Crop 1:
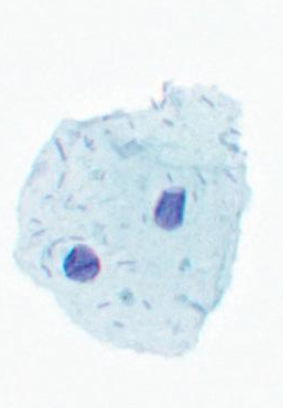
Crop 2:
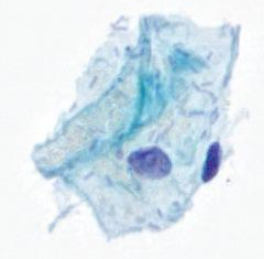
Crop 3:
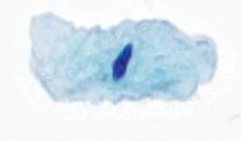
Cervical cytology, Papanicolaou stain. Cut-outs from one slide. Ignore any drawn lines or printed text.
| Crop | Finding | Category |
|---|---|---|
| 1 | intermediate squamous cell(s) | normal cellular component |
| 2 | intermediate squamous cell(s) | normal cellular component |
| 3 | superficial squamous cell(s) | normal cellular component |